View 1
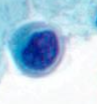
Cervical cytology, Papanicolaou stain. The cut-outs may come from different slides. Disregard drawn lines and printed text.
{"finding": "HSIL", "category": "epithelial cell abnormality, squamous"}
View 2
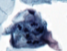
{"finding": "Gardnerella vaginalis", "category": "organism"}
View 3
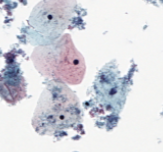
{"finding": "superficial squamous cell(s)", "category": "normal cellular component"}
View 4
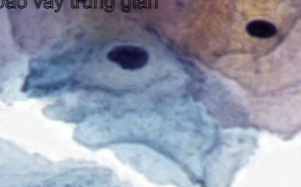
{"finding": "intermediate squamous cell(s)", "category": "normal cellular component"}
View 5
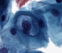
{"finding": "LSIL", "category": "epithelial cell abnormality, squamous"}